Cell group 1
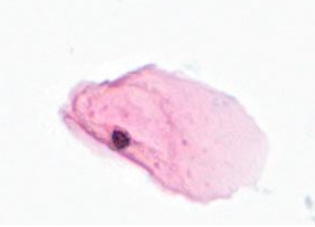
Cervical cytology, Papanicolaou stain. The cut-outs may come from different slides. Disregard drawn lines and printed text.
The finding here is superficial squamous cell(s).
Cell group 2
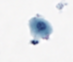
Squamous metaplasia. Category: non-neoplastic finding.
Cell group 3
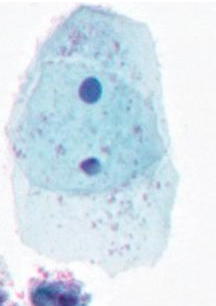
Superficial squamous cell(s).
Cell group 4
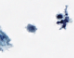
Trichomonas vaginalis. Category: organism.